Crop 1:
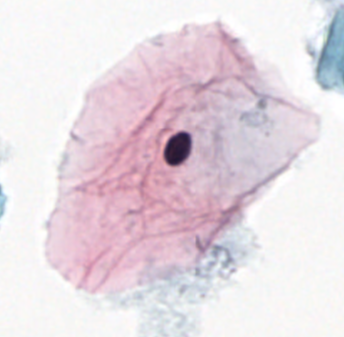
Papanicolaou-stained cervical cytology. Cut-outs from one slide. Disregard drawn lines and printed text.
{"finding": "superficial squamous cell(s)", "category": "normal cellular component"}
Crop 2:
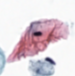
{"finding": "superficial squamous cell(s)", "category": "normal cellular component"}
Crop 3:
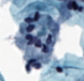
{"finding": "endocervical cell(s)", "category": "normal cellular component"}
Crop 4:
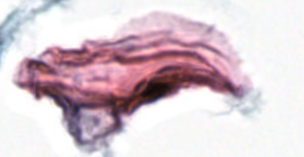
{"finding": "superficial squamous cell(s)", "category": "normal cellular component"}
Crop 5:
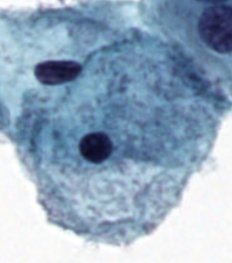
{"finding": "Gardnerella vaginalis", "category": "organism"}
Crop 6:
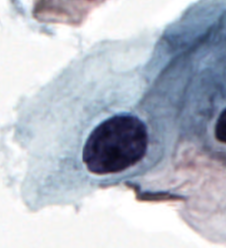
{"finding": "LSIL", "category": "epithelial cell abnormality, squamous"}